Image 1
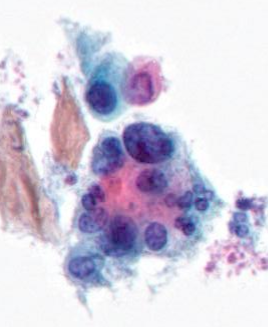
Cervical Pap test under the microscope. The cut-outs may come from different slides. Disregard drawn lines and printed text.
Seen here: HSIL (category: epithelial cell abnormality, squamous).
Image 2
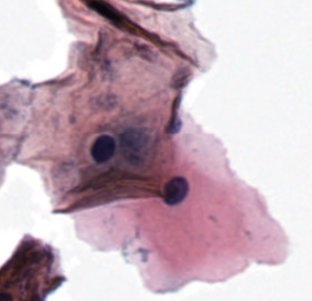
Read as superficial squamous cell(s).
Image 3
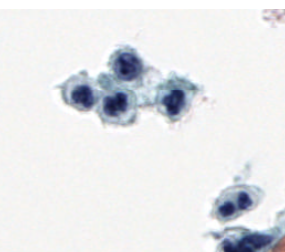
Read as neutrophil(s).
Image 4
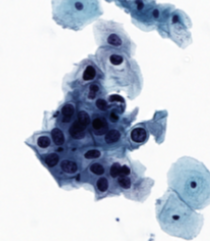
Interpretation: HSIL.
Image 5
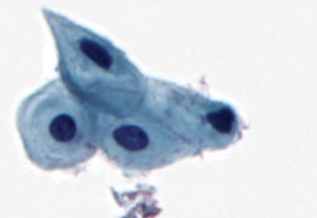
The finding here is squamous metaplasia.
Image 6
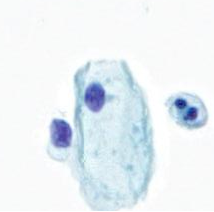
Interpretation: intermediate squamous cell(s).
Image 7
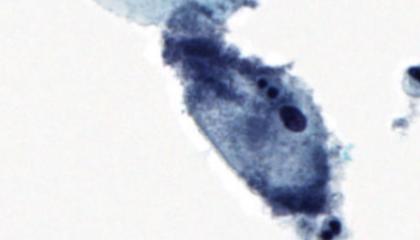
This shows shift in flora suggestive of bacterial vaginosis.
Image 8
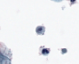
Trichomonas vaginalis.